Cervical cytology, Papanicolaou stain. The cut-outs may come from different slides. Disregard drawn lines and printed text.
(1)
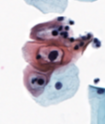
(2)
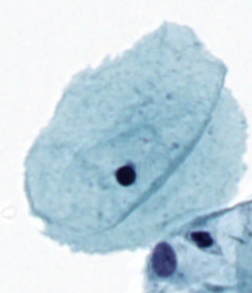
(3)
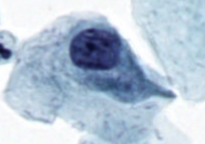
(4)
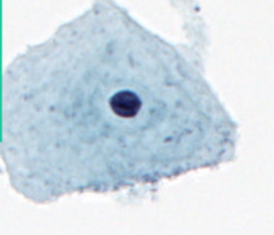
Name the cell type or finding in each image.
Image 1: low-grade squamous intraepithelial lesion (LSIL)
Image 2: superficial squamous cell(s)
Image 3: atypical squamous cells of undetermined significance (ASC-US)
Image 4: intermediate squamous cell(s)